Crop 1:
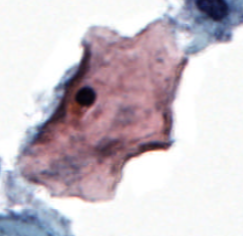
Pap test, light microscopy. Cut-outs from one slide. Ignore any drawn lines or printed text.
Interpretation: superficial squamous cell(s).
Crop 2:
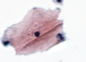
Interpretation: superficial squamous cell(s).
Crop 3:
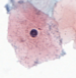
Interpretation: superficial squamous cell(s).
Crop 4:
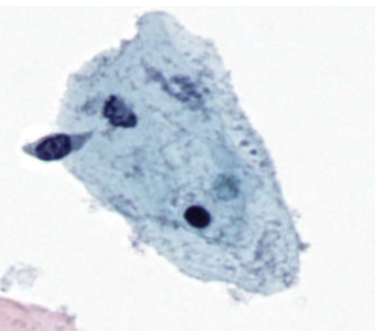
Superficial squamous cell(s). Category: normal cellular component.
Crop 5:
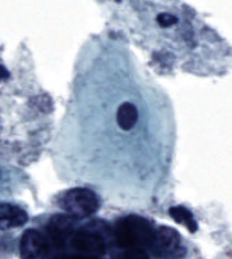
Intermediate squamous cell(s). Category: normal cellular component.
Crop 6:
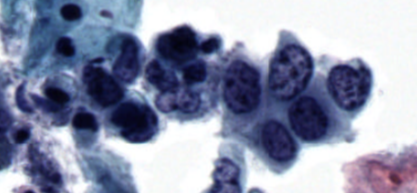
The finding here is HSIL.
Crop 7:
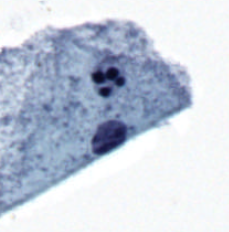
Interpretation: intermediate squamous cell(s).
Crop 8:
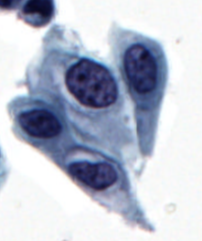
Interpretation: ASC-H.